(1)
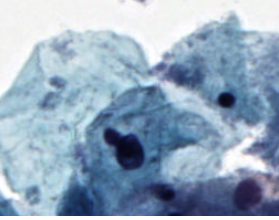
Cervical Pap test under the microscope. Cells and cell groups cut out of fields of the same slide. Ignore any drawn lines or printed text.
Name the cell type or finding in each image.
Interpretation: atypical squamous cells of undetermined significance (ASC-US).
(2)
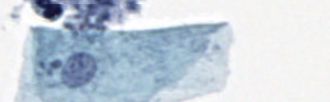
Interpretation: intermediate squamous cell(s).
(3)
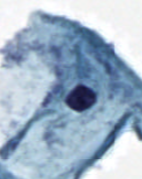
The finding here is superficial squamous cell(s).